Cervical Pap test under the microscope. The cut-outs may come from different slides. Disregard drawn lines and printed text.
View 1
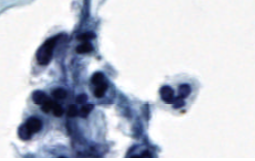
The finding here is polymorphonuclear neutrophil(s).
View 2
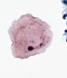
Interpretation: superficial squamous cell(s).